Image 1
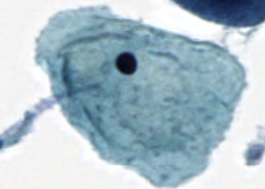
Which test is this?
Pap test, light microscopy.
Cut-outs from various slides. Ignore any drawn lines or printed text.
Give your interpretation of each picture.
This shows intermediate squamous cell(s).
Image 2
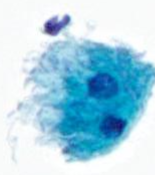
Read as squamous metaplasia.
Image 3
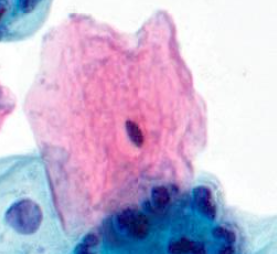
This shows superficial squamous cell(s).
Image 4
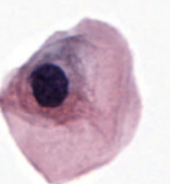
The finding here is ASC-US.
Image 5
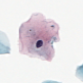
Interpretation: superficial squamous cell(s).
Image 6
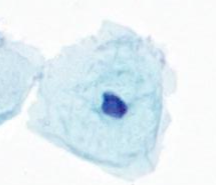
Intermediate squamous cell(s).
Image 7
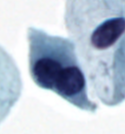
Endocervical cell(s).
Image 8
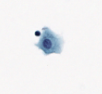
Squamous metaplasia. Category: non-neoplastic finding.